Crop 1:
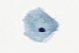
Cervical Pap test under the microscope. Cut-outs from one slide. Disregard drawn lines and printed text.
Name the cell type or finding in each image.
Interpretation: shift in flora suggestive of bacterial vaginosis.
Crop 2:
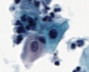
Interpretation: intermediate squamous cell(s).
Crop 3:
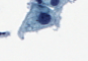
Read as squamous metaplasia.
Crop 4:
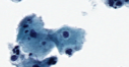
Intermediate squamous cell(s).
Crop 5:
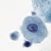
Seen here: squamous metaplasia (category: non-neoplastic finding).
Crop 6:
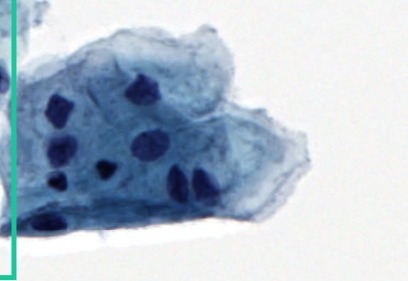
Read as intermediate squamous cell(s).